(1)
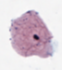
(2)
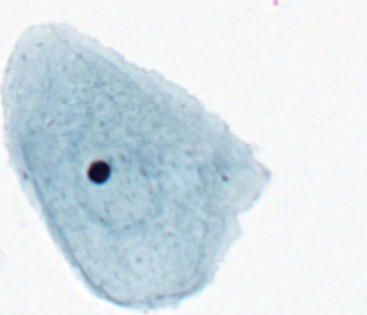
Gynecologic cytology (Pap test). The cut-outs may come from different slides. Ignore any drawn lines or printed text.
Image 1: superficial squamous cell(s)
Image 2: superficial squamous cell(s)